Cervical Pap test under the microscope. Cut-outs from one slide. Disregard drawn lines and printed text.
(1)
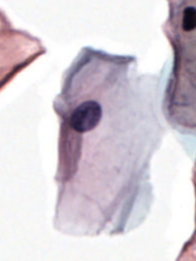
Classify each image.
Read as intermediate squamous cell(s).
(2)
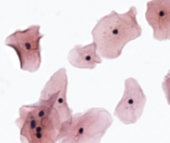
Seen here: superficial squamous cell(s) (category: normal cellular component).
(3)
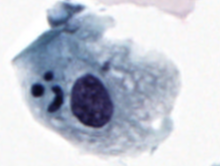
This shows squamous cell(s) with repair.
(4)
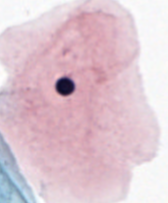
Interpretation: superficial squamous cell(s).
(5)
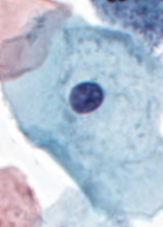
The finding here is intermediate squamous cell(s).
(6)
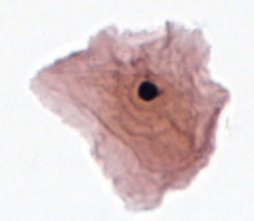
Seen here: superficial squamous cell(s) (category: normal cellular component).